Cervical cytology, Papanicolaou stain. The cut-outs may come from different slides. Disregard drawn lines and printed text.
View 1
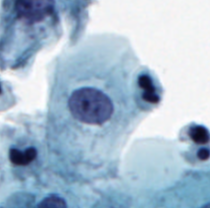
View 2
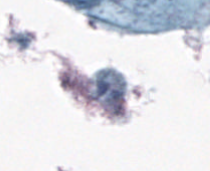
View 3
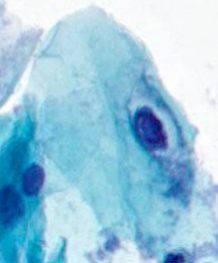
View 1: intermediate squamous cell(s)
View 2: Trichomonas vaginalis
View 3: intermediate squamous cell(s)